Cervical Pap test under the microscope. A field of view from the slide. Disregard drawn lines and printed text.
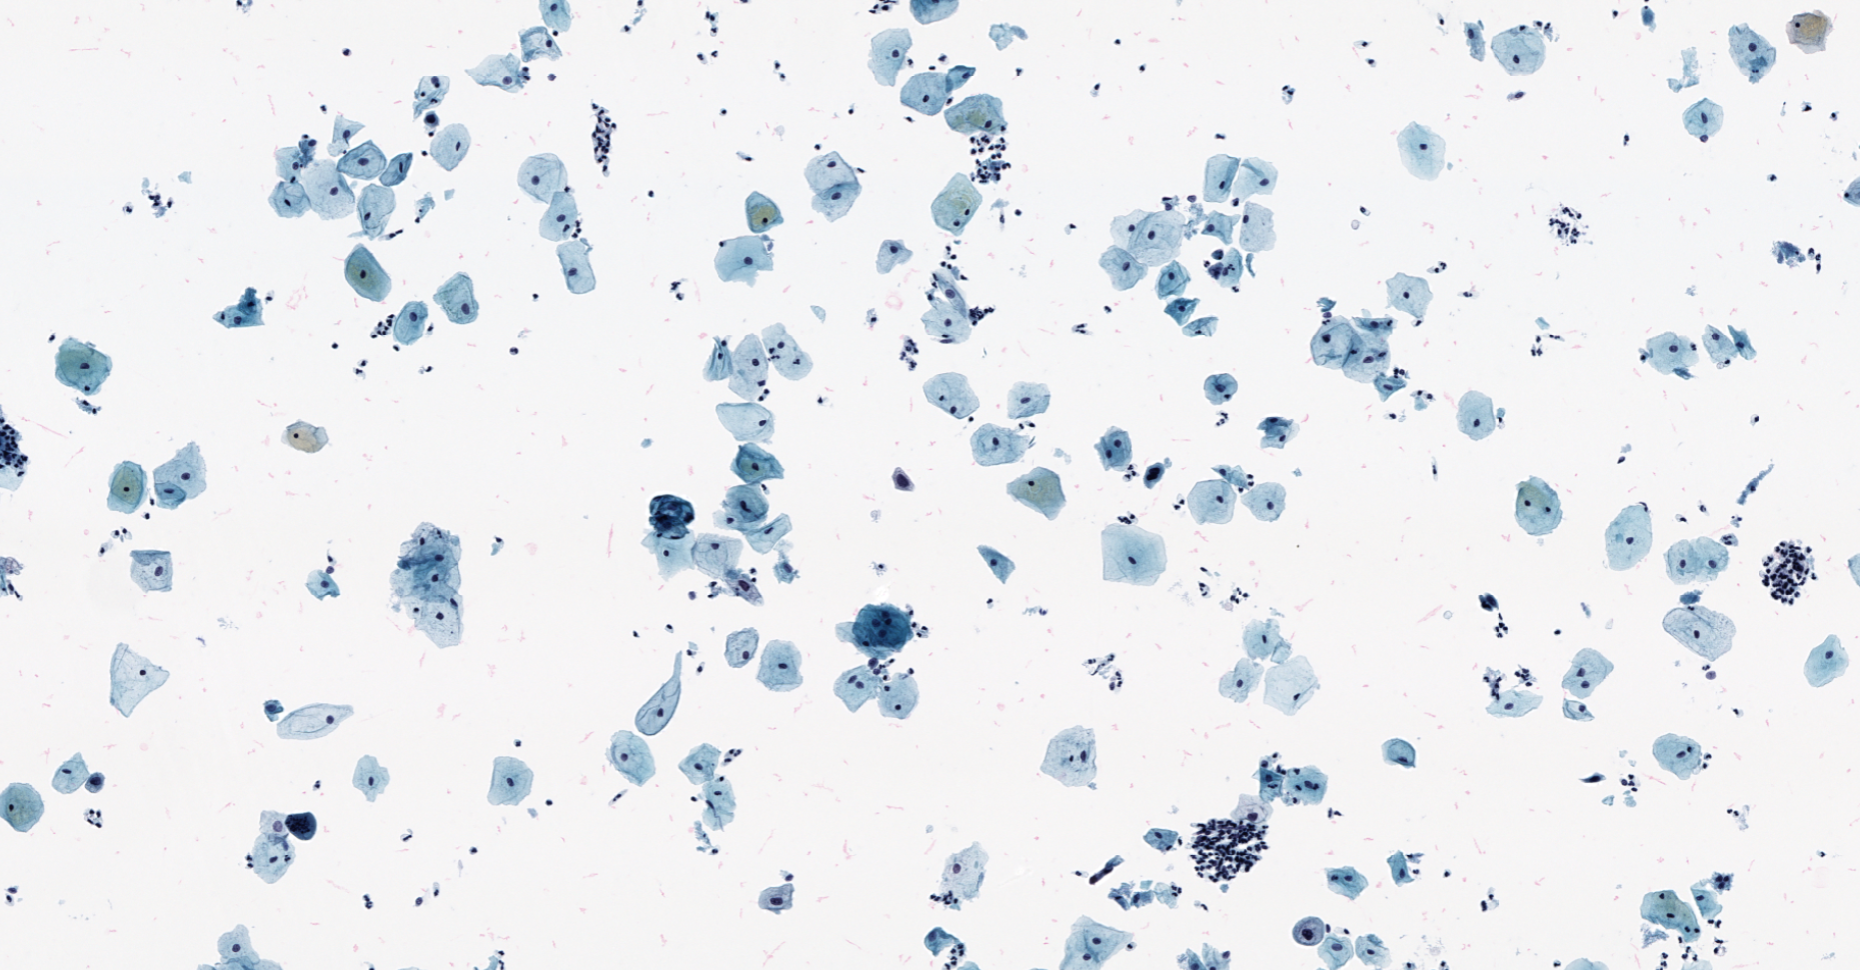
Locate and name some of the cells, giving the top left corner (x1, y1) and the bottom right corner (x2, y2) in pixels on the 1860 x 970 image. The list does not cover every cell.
ASC-H at x1=411, y1=106, x2=455, y2=140
Pregnancy-associated change at x1=722, y1=181, x2=808, y2=242
ASC-H at x1=828, y1=425, x2=999, y2=532
ASC-H at x1=1107, y1=447, x2=1191, y2=504
Parabasal cell(s) at x1=1168, y1=362, x2=1257, y2=421